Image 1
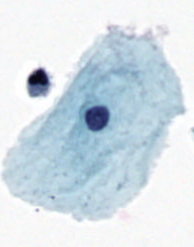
Gynecologic cytology (Pap test).
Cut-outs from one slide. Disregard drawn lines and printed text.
The finding here is intermediate squamous cell(s).
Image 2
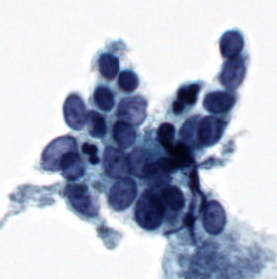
Seen here: HSIL (category: epithelial cell abnormality, squamous).
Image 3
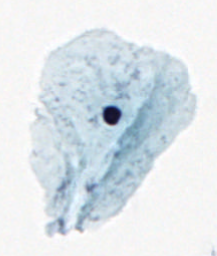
This shows superficial squamous cell(s).
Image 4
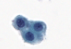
Squamous metaplasia. Category: non-neoplastic finding.